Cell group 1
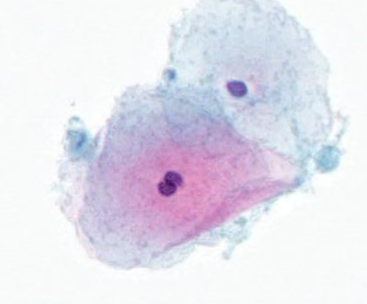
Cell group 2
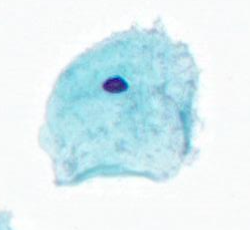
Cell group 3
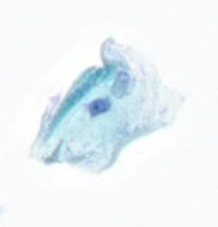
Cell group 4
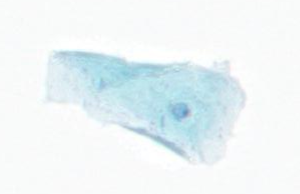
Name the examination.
Papanicolaou-stained cervical cytology.
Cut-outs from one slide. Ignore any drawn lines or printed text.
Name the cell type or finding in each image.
Cell group 1: Trichomonas vaginalis
Cell group 2: superficial squamous cell(s)
Cell group 3: intermediate squamous cell(s)
Cell group 4: superficial squamous cell(s)